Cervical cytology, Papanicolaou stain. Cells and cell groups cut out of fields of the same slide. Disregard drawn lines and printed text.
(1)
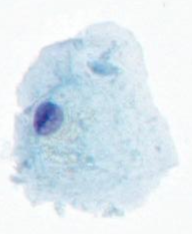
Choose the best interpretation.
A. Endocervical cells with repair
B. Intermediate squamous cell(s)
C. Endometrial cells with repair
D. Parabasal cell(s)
B. Intermediate squamous cell(s)
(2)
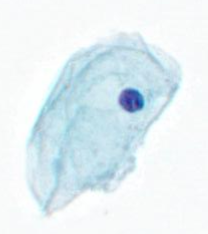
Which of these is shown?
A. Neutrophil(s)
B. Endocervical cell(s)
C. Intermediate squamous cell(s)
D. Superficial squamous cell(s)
C. Intermediate squamous cell(s)